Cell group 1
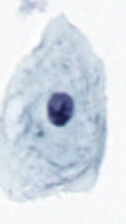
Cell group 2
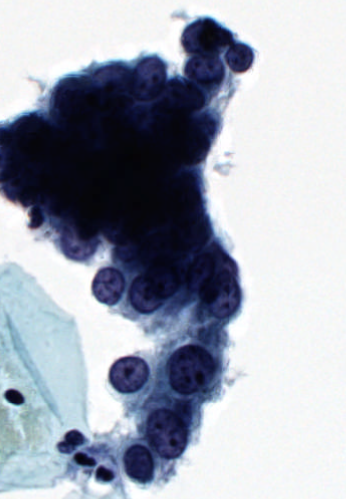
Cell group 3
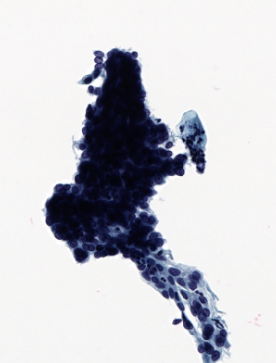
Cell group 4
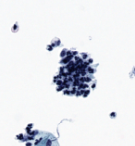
Pap test, light microscopy.
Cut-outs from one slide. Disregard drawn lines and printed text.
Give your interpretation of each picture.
Cell group 1: intermediate squamous cell(s)
Cell group 2: atypical squamous cells, cannot exclude HSIL (ASC-H)
Cell group 3: atypical squamous cells, cannot exclude HSIL (ASC-H)
Cell group 4: neutrophil(s)